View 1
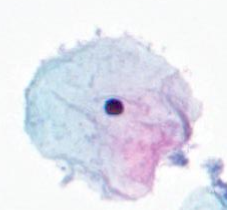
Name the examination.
Gynecologic cytology (Pap test).
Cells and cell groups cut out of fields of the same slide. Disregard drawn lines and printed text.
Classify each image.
Superficial squamous cell(s).
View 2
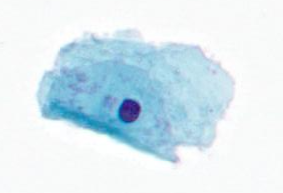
The finding here is superficial squamous cell(s).
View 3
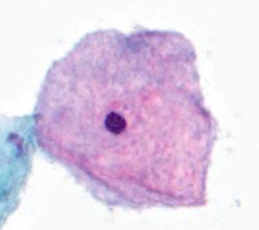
Seen here: superficial squamous cell(s) (category: normal cellular component).
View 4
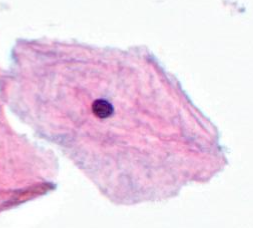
Read as superficial squamous cell(s).
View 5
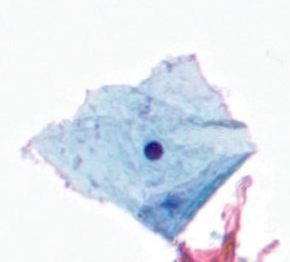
Read as superficial squamous cell(s).